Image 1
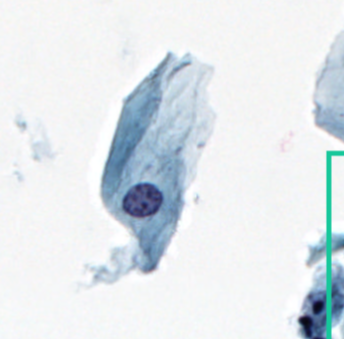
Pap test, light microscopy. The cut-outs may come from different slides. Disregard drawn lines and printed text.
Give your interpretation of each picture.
Intermediate squamous cell(s).
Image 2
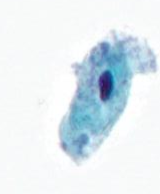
Read as Gardnerella vaginalis.
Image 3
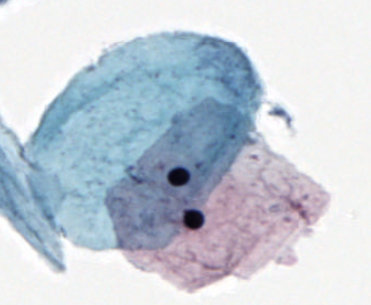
Superficial squamous cell(s). Category: normal cellular component.